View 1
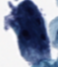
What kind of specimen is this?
Cervical Pap test under the microscope.
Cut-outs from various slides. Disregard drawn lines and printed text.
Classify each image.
Interpretation: Gardnerella vaginalis.
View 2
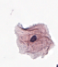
Read as superficial squamous cell(s).